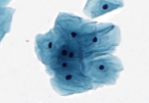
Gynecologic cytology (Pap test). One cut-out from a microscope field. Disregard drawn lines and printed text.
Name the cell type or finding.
Seen here: intermediate squamous cell(s) (category: normal cellular component).